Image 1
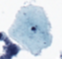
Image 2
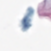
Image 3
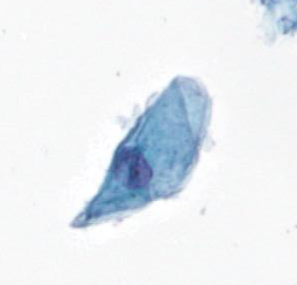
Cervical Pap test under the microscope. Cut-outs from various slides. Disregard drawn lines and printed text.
Image 1: superficial squamous cell(s)
Image 2: Trichomonas vaginalis
Image 3: intermediate squamous cell(s)